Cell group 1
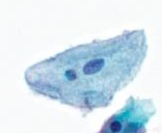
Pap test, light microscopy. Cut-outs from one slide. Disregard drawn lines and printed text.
Finding: intermediate squamous cell(s)
Category: normal cellular component
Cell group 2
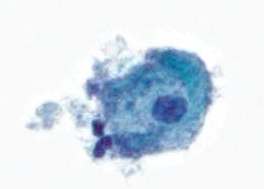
Finding: Gardnerella vaginalis (shift in flora suggestive of bacterial vaginosis)
Category: organism
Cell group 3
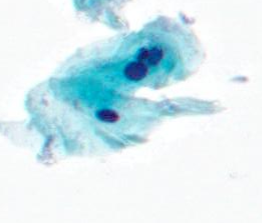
Finding: superficial squamous cell(s)
Category: normal cellular component
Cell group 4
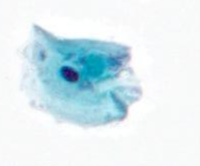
Finding: superficial squamous cell(s)
Category: normal cellular component
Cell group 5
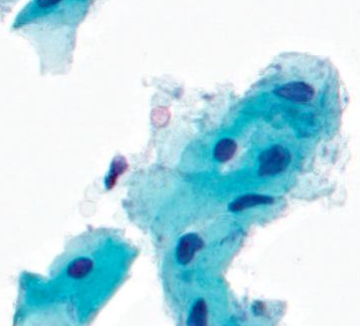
Finding: intermediate squamous cell(s)
Category: normal cellular component